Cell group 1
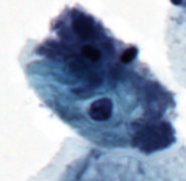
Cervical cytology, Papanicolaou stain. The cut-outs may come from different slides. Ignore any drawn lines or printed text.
Finding: superficial squamous cell(s)
Category: normal cellular component
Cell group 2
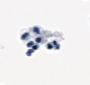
Finding: neutrophil(s)
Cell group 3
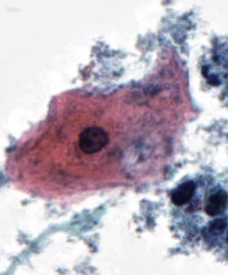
Finding: intermediate squamous cell(s)
Category: normal cellular component
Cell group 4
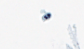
Finding: neutrophil(s)